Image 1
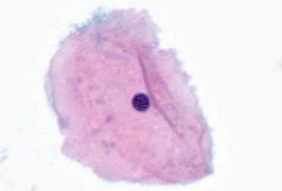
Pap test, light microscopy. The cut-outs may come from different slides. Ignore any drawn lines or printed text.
Finding: superficial squamous cell(s)
Category: normal cellular component
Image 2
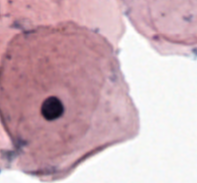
Finding: superficial squamous cell(s)
Category: normal cellular component
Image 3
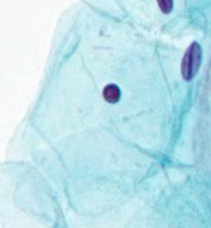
Finding: superficial squamous cell(s)
Category: normal cellular component
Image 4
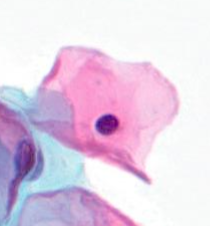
Finding: superficial squamous cell(s)
Category: normal cellular component
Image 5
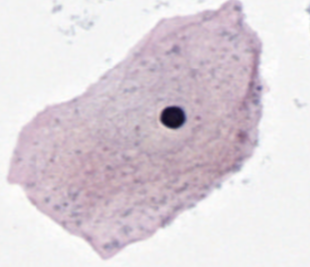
Finding: superficial squamous cell(s)
Category: normal cellular component
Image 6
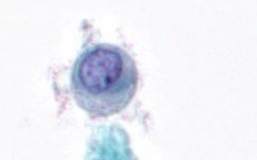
Finding: ASC-H
Category: epithelial cell abnormality, squamous
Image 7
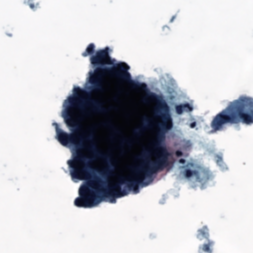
Finding: atypical endocervical cells, NOS
Category: epithelial cell abnormality, glandular
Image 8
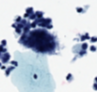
Finding: Actinomyces spp.
Category: organism